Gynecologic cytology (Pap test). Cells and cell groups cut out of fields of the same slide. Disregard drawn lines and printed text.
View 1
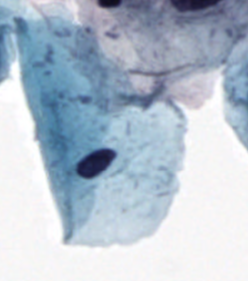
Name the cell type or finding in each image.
This shows superficial squamous cell(s).
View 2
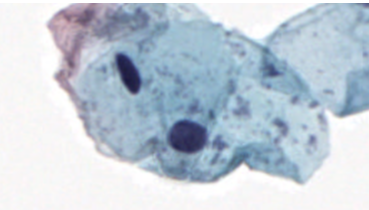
Interpretation: superficial squamous cell(s).
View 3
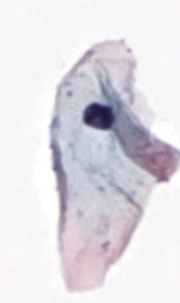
Read as superficial squamous cell(s).
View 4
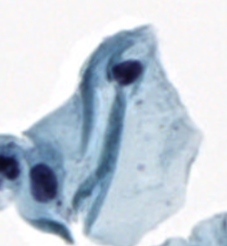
The finding here is intermediate squamous cell(s).